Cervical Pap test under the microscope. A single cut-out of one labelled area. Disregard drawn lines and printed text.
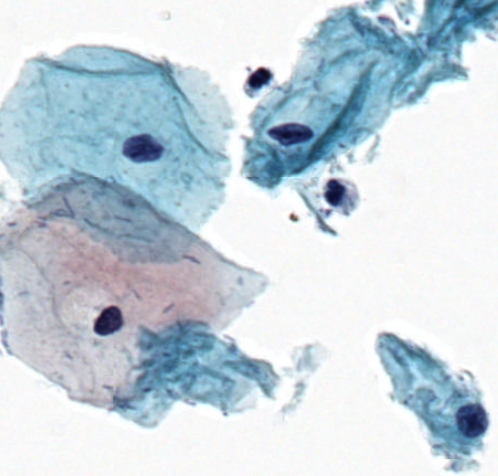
Intermediate squamous cell(s). Category: normal cellular component.